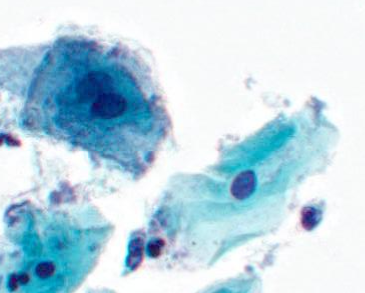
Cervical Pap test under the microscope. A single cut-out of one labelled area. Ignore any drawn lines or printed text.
This shows intermediate squamous cell(s).